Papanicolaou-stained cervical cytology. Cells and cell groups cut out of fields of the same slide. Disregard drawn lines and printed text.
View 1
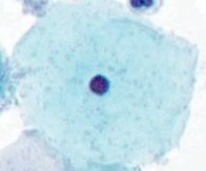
Finding: superficial squamous cell(s)
Category: normal cellular component
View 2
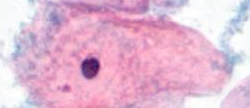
Finding: superficial squamous cell(s)
Category: normal cellular component
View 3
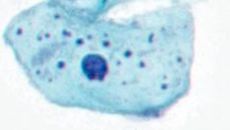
Finding: intermediate squamous cell(s)
Category: normal cellular component
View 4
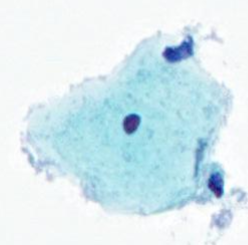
Finding: superficial squamous cell(s)
Category: normal cellular component
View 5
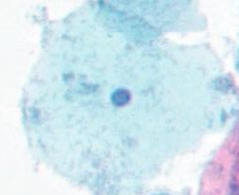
Finding: superficial squamous cell(s)
Category: normal cellular component